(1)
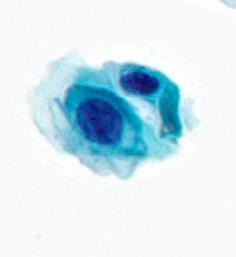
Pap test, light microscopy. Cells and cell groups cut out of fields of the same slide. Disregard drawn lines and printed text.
Finding: ASC-US
Category: epithelial cell abnormality, squamous
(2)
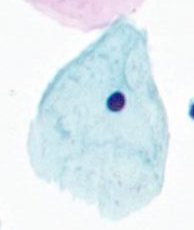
Finding: superficial squamous cell(s)
Category: normal cellular component
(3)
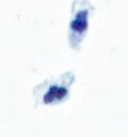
Finding: polymorphonuclear neutrophil(s)
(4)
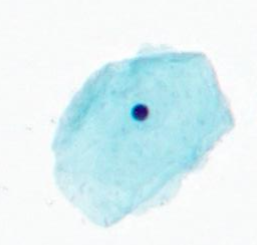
Finding: superficial squamous cell(s)
Category: normal cellular component
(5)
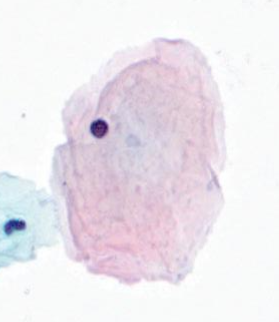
Finding: superficial squamous cell(s)
Category: normal cellular component